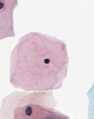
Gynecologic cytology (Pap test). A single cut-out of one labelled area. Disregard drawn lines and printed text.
Finding: superficial squamous cell(s)
Category: normal cellular component